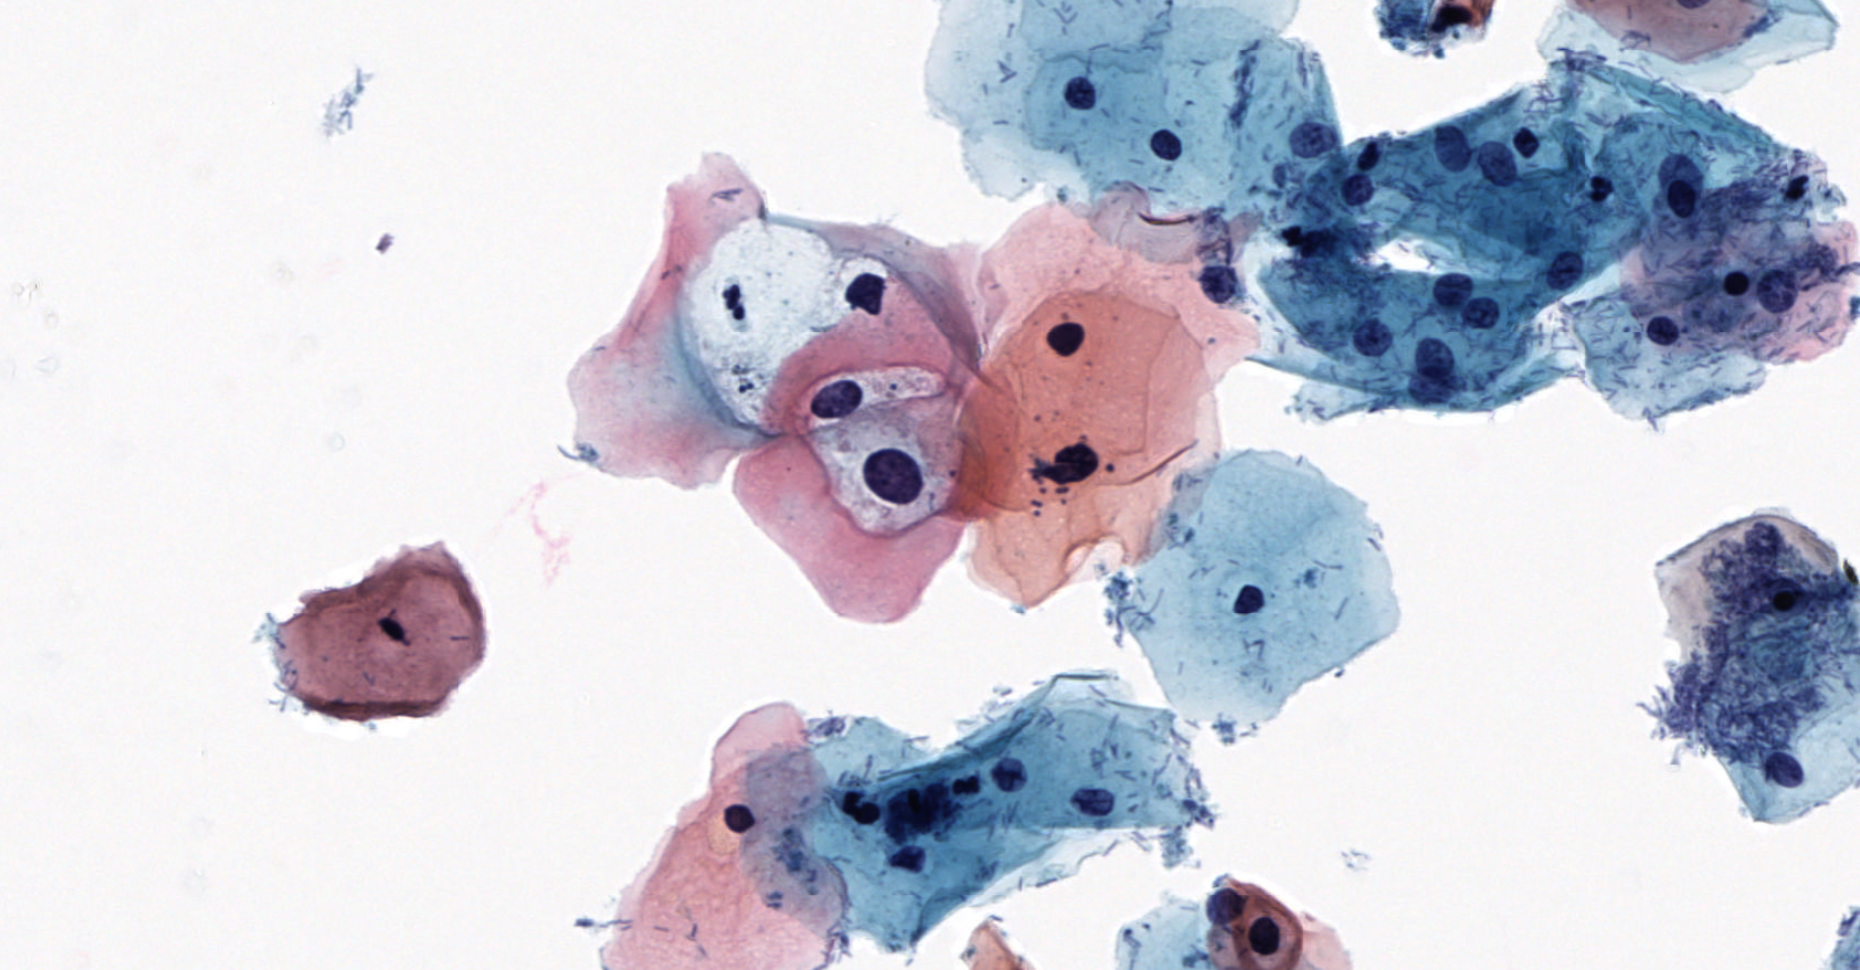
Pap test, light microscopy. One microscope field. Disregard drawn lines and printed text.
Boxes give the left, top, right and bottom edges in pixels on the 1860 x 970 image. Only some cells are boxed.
1. LSIL: left=481, top=125, right=1090, bottom=650